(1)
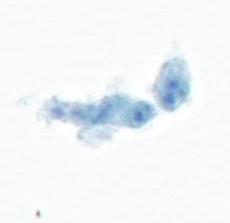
Cervical Pap test under the microscope.
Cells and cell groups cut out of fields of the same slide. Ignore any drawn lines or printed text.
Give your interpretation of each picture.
The finding here is Trichomonas vaginalis.
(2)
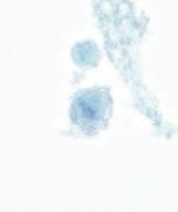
Trichomonas vaginalis. Category: organism.
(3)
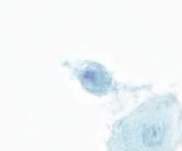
Seen here: Trichomonas vaginalis (category: organism).
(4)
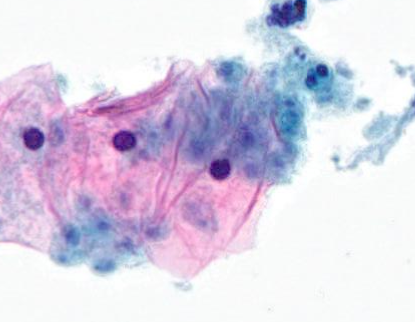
Seen here: Trichomonas vaginalis (category: organism).